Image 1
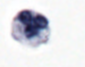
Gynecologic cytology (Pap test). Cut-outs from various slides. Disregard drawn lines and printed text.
Read as neutrophil(s).
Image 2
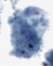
This shows intermediate squamous cell(s).
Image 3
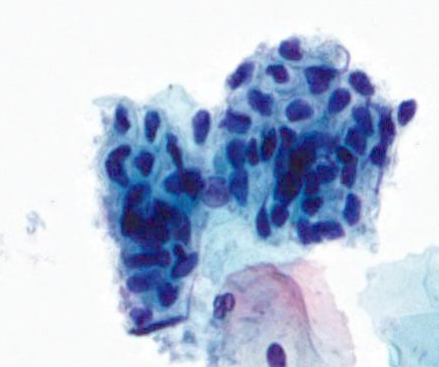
Seen here: endocervical cell(s) (category: normal cellular component).
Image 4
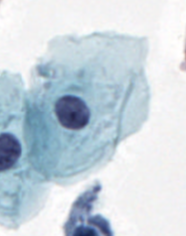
Interpretation: intermediate squamous cell(s).